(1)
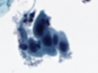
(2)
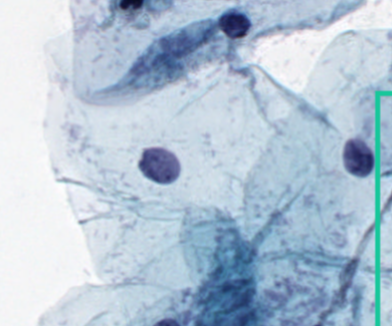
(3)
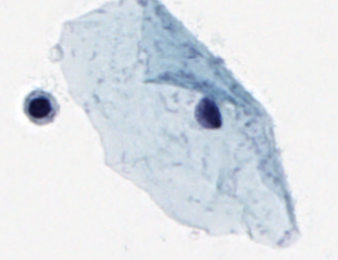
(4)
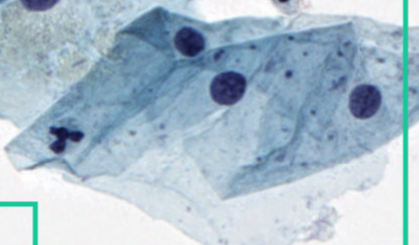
Gynecologic cytology (Pap test).
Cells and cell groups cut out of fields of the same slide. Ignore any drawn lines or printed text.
Image 1: ASC-US
Image 2: intermediate squamous cell(s)
Image 3: intermediate squamous cell(s)
Image 4: intermediate squamous cell(s)